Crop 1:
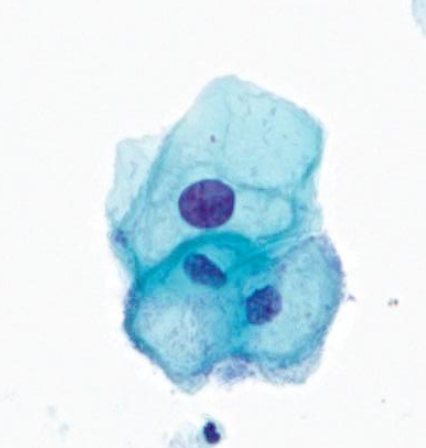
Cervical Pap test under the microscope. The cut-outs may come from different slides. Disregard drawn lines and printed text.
Read as LSIL.
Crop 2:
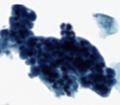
Endocervical cells with repair.
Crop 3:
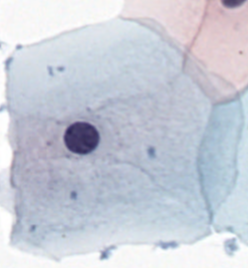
This shows intermediate squamous cell(s).
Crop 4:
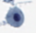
Read as parabasal cell(s).
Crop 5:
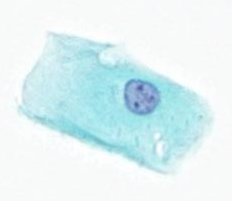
This shows intermediate squamous cell(s).
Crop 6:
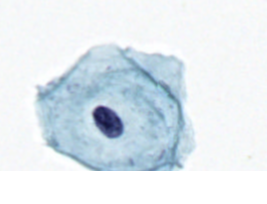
Interpretation: intermediate squamous cell(s).
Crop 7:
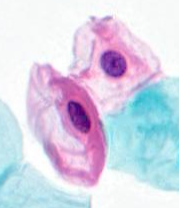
The finding here is ASC-US.
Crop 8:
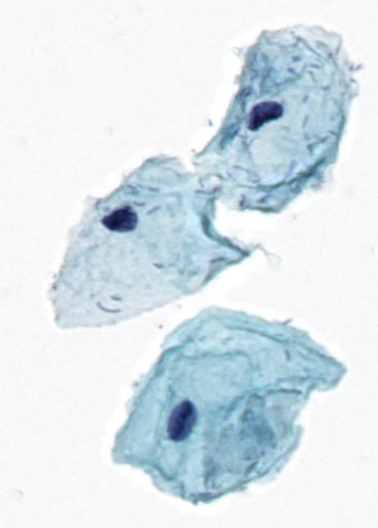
This shows intermediate squamous cell(s).